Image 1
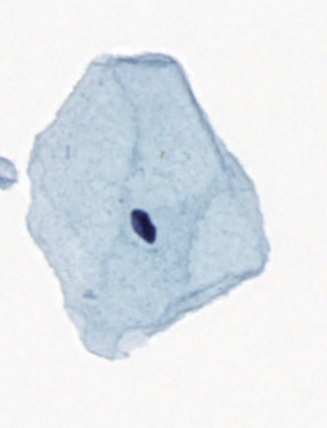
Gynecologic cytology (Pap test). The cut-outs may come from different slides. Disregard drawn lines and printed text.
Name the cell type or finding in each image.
The finding here is superficial squamous cell(s).
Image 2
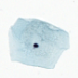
Superficial squamous cell(s). Category: normal cellular component.
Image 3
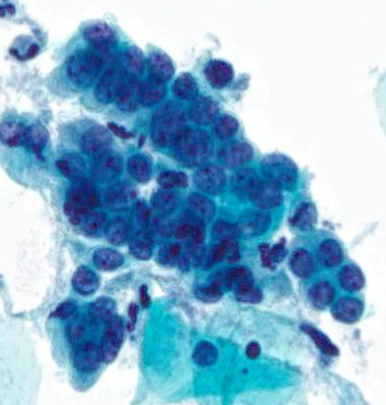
This shows endocervical glandular cell(s).
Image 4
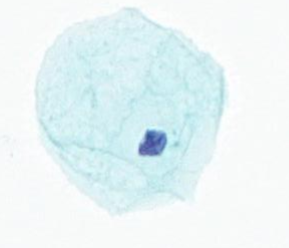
Read as intermediate squamous cell(s).
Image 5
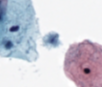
Seen here: Trichomonas vaginalis (category: organism).
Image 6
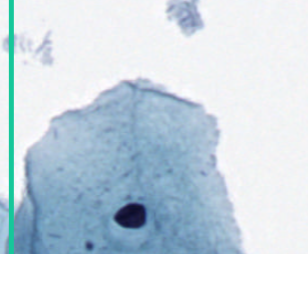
Intermediate squamous cell(s).
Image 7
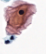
The finding here is superficial squamous cell(s).
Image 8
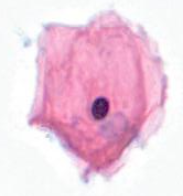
The finding here is superficial squamous cell(s).